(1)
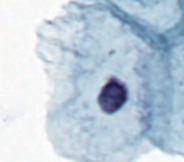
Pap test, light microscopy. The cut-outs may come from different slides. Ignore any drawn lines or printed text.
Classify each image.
Read as intermediate squamous cell(s).
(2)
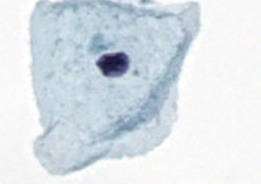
The finding here is intermediate squamous cell(s).
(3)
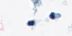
The finding here is neutrophil(s).